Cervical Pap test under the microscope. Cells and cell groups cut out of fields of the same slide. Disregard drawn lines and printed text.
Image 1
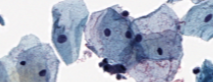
Finding: intermediate squamous cell(s)
Category: normal cellular component
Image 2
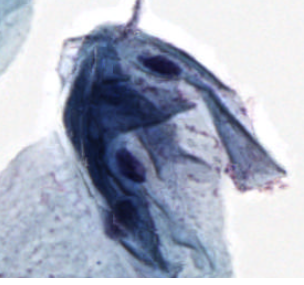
Finding: intermediate squamous cell(s)
Category: normal cellular component
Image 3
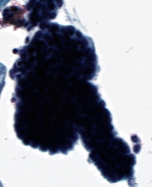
Finding: endometrial cells
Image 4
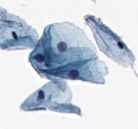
Finding: intermediate squamous cell(s)
Category: normal cellular component
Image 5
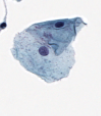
Finding: intermediate squamous cell(s)
Category: normal cellular component
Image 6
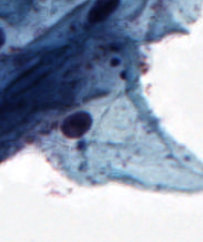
Finding: intermediate squamous cell(s)
Category: normal cellular component
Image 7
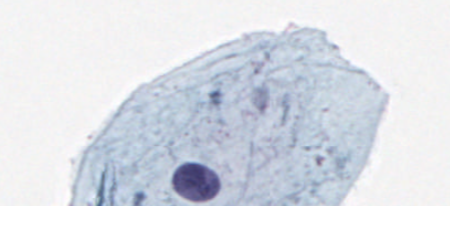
Finding: intermediate squamous cell(s)
Category: normal cellular component
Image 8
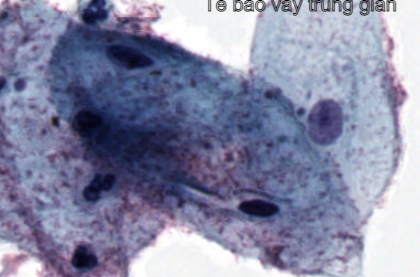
Finding: intermediate squamous cell(s)
Category: normal cellular component